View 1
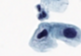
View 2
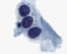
Pap test, light microscopy.
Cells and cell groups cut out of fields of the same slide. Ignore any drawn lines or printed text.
View 1: LSIL
View 2: ASC-H